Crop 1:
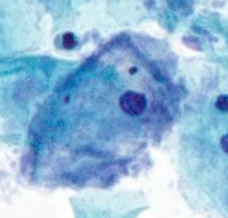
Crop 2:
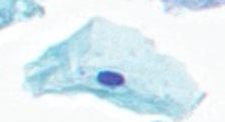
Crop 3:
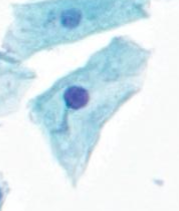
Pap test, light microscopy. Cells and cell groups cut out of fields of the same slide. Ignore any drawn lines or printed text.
Crop 1: Gardnerella vaginalis (shift in flora suggestive of bacterial vaginosis)
Crop 2: intermediate squamous cell(s)
Crop 3: intermediate squamous cell(s)